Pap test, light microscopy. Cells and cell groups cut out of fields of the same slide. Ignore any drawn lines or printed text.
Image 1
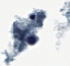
Polymorphonuclear neutrophil(s).
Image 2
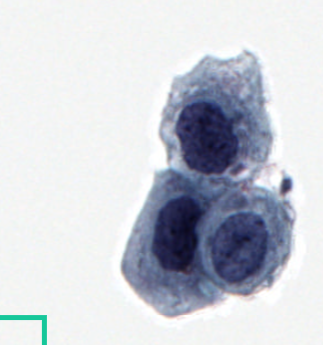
Atypical squamous cells, cannot exclude HSIL (ASC-H).
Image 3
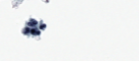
Interpretation: polymorphonuclear neutrophil(s).
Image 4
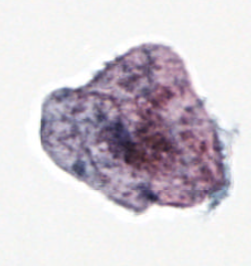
Seen here: superficial squamous cell(s) (category: normal cellular component).
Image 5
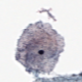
Interpretation: superficial squamous cell(s).